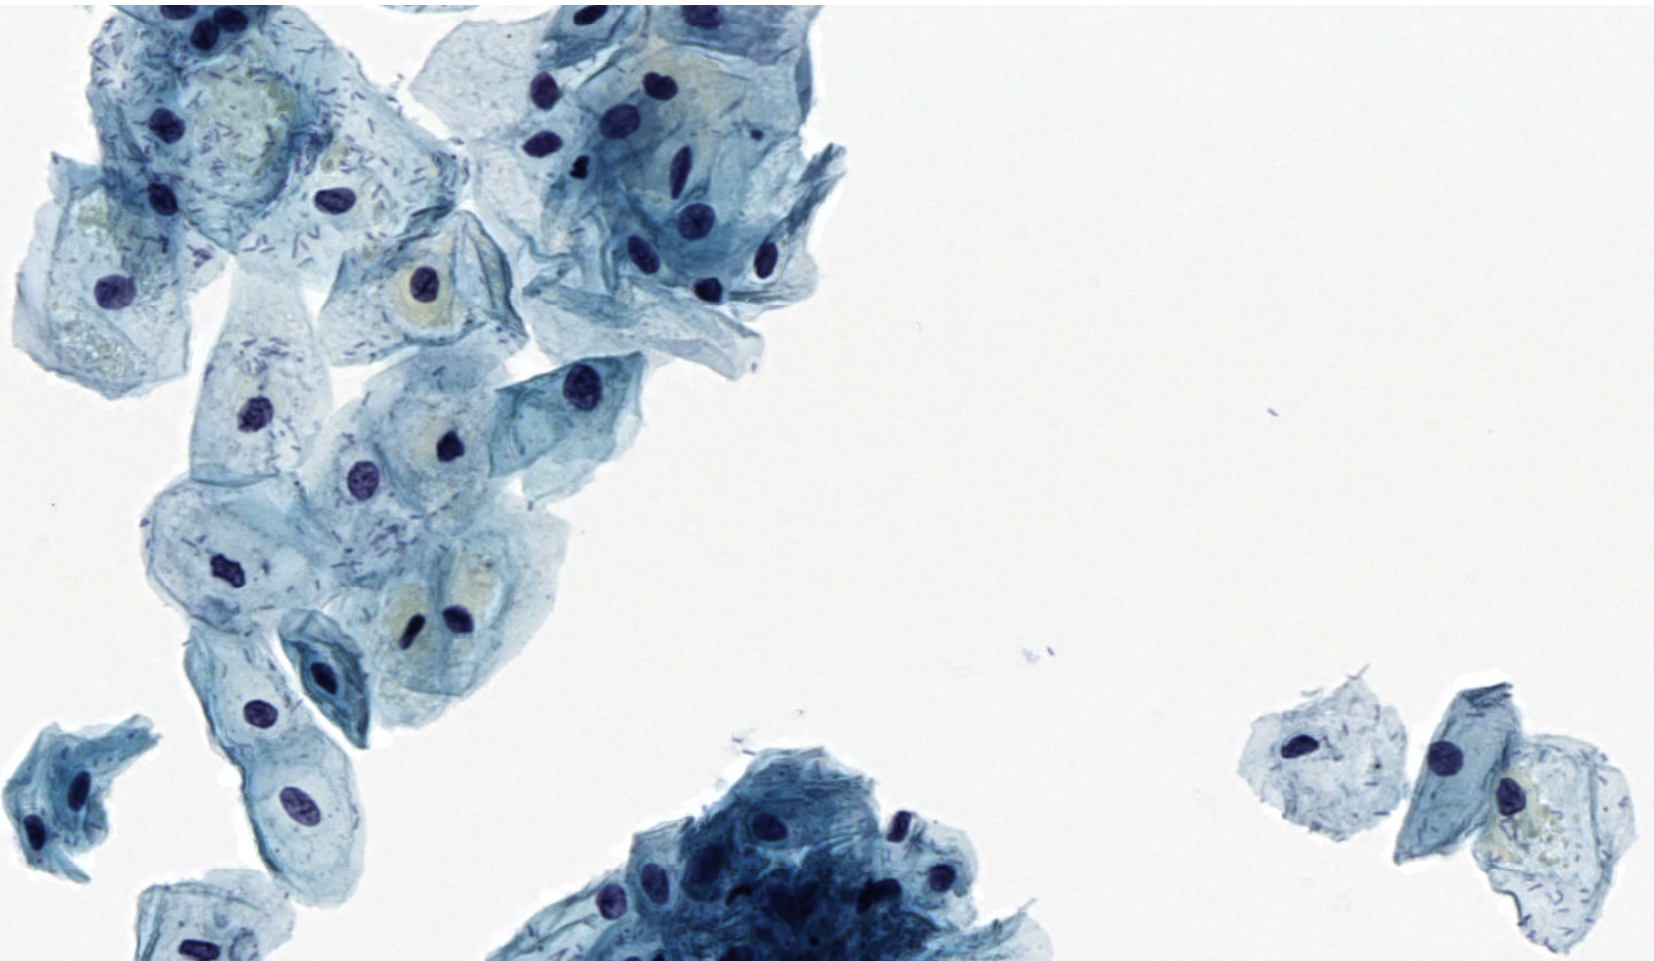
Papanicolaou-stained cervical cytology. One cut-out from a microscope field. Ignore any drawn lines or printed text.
The finding here is intermediate squamous cell(s).